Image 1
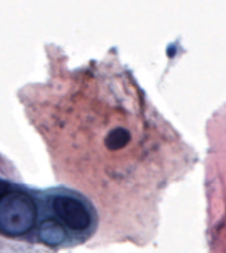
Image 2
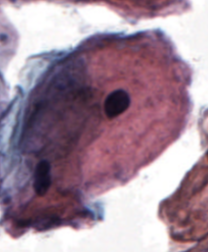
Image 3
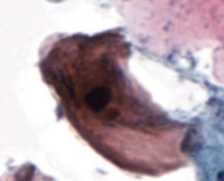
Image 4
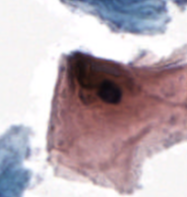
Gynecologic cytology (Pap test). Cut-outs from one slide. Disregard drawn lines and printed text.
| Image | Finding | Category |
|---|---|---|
| 1 | superficial squamous cell(s) | normal cellular component |
| 2 | superficial squamous cell(s) | normal cellular component |
| 3 | superficial squamous cell(s) | normal cellular component |
| 4 | superficial squamous cell(s) | normal cellular component |